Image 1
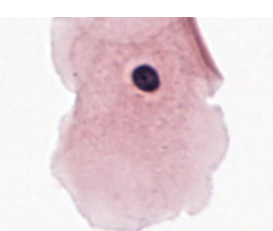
Cervical Pap test under the microscope.
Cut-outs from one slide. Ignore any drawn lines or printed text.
Finding: superficial squamous cell(s)
Category: normal cellular component
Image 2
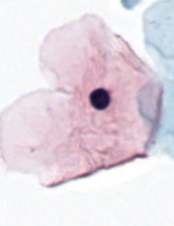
Finding: superficial squamous cell(s)
Category: normal cellular component